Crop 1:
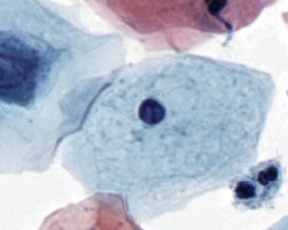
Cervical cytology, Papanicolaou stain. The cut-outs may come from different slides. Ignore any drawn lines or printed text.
Interpretation: superficial squamous cell(s).
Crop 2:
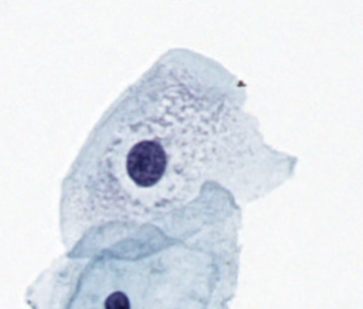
ASC-US. Category: epithelial cell abnormality, squamous.
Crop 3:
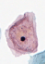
Read as superficial squamous cell(s).
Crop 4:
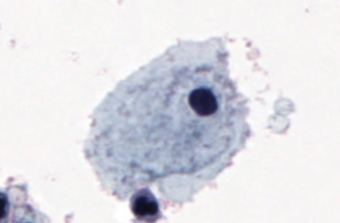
Superficial squamous cell(s).
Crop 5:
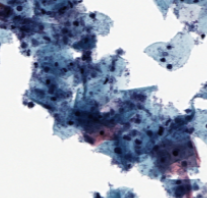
This shows Gardnerella vaginalis.